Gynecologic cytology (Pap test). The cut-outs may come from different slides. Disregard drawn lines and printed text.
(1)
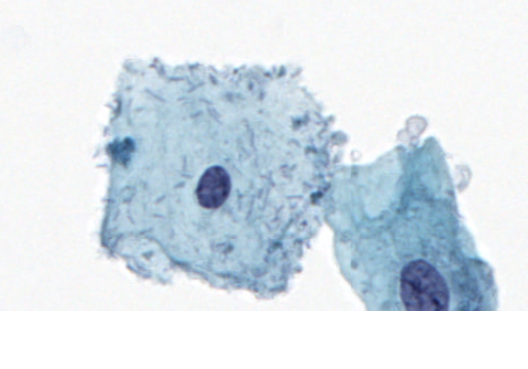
Intermediate squamous cell(s).
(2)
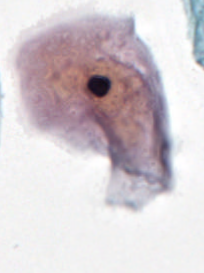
Superficial squamous cell(s).
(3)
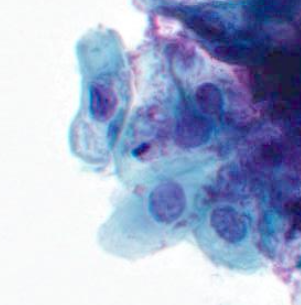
The finding here is low-grade squamous intraepithelial lesion (LSIL).